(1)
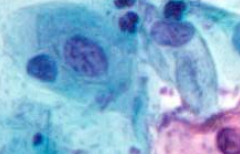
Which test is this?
Cervical Pap test under the microscope.
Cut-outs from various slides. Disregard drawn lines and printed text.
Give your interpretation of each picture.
Low-grade squamous intraepithelial lesion (LSIL).
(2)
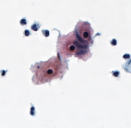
The finding here is squamous cell(s) with a perinuclear halo.